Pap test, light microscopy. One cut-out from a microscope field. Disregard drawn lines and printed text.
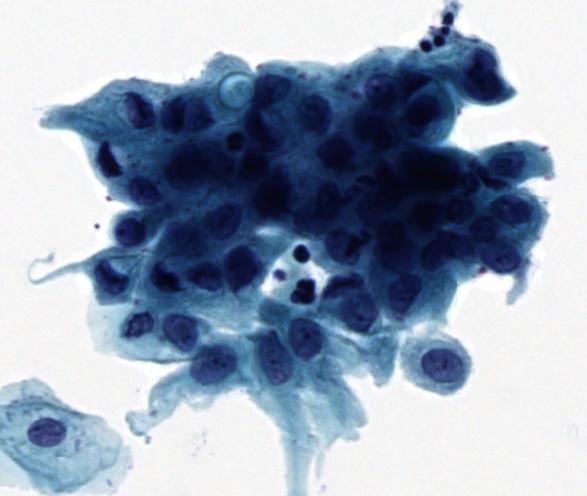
Finding: parabasal cell(s)
Category: normal cellular component